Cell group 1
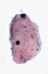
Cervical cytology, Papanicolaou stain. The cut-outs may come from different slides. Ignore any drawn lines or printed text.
This shows superficial squamous cell(s).
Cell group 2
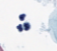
This shows neutrophil(s).
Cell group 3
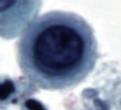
Seen here: basal cell(s) (category: normal cellular component).
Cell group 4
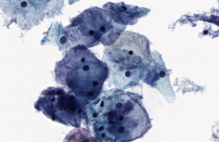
Gardnerella vaginalis. Category: organism.
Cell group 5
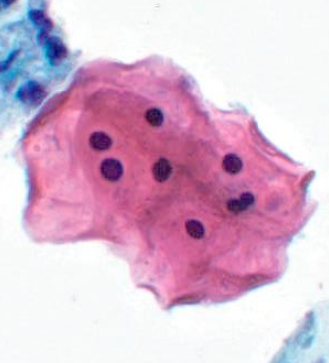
Seen here: superficial squamous cell(s) (category: normal cellular component).
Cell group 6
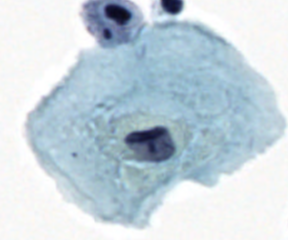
Read as intermediate squamous cell(s).
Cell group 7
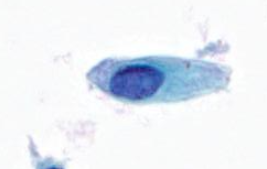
The finding here is ASC-H.
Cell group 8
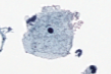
The finding here is superficial squamous cell(s).